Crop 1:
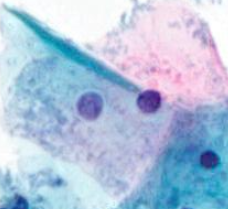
Cervical Pap test under the microscope.
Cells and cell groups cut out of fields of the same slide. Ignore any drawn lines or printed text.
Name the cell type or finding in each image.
Read as superficial squamous cell(s).
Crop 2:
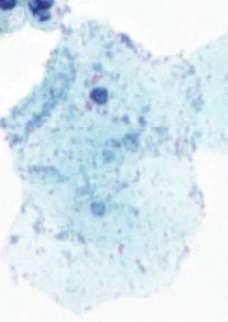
This shows Gardnerella vaginalis (shift in flora suggestive of bacterial vaginosis).
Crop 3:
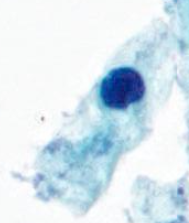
Low-grade squamous intraepithelial lesion (LSIL). Category: epithelial cell abnormality, squamous.
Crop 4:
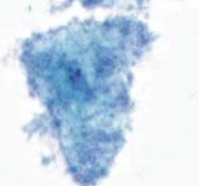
The finding here is Gardnerella vaginalis (shift in flora suggestive of bacterial vaginosis).
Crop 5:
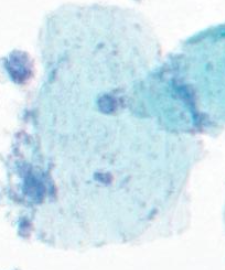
Seen here: superficial squamous cell(s) (category: normal cellular component).
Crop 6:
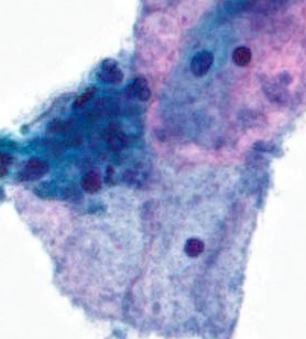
This shows Gardnerella vaginalis (shift in flora suggestive of bacterial vaginosis).
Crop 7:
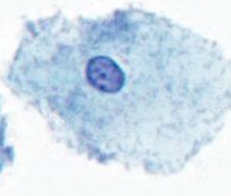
Interpretation: atypical squamous cells of undetermined significance (ASC-US).
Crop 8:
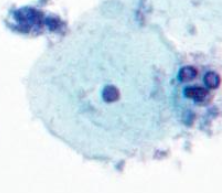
Superficial squamous cell(s). Category: normal cellular component.